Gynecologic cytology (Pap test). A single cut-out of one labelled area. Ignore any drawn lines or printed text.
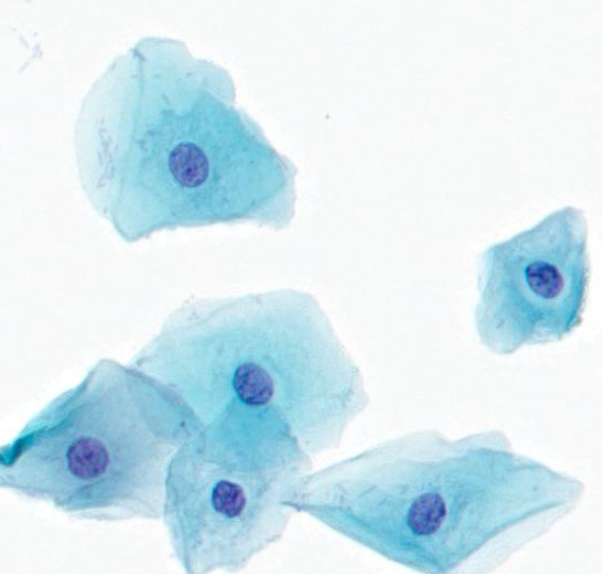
Intermediate squamous cell(s). Category: normal cellular component.